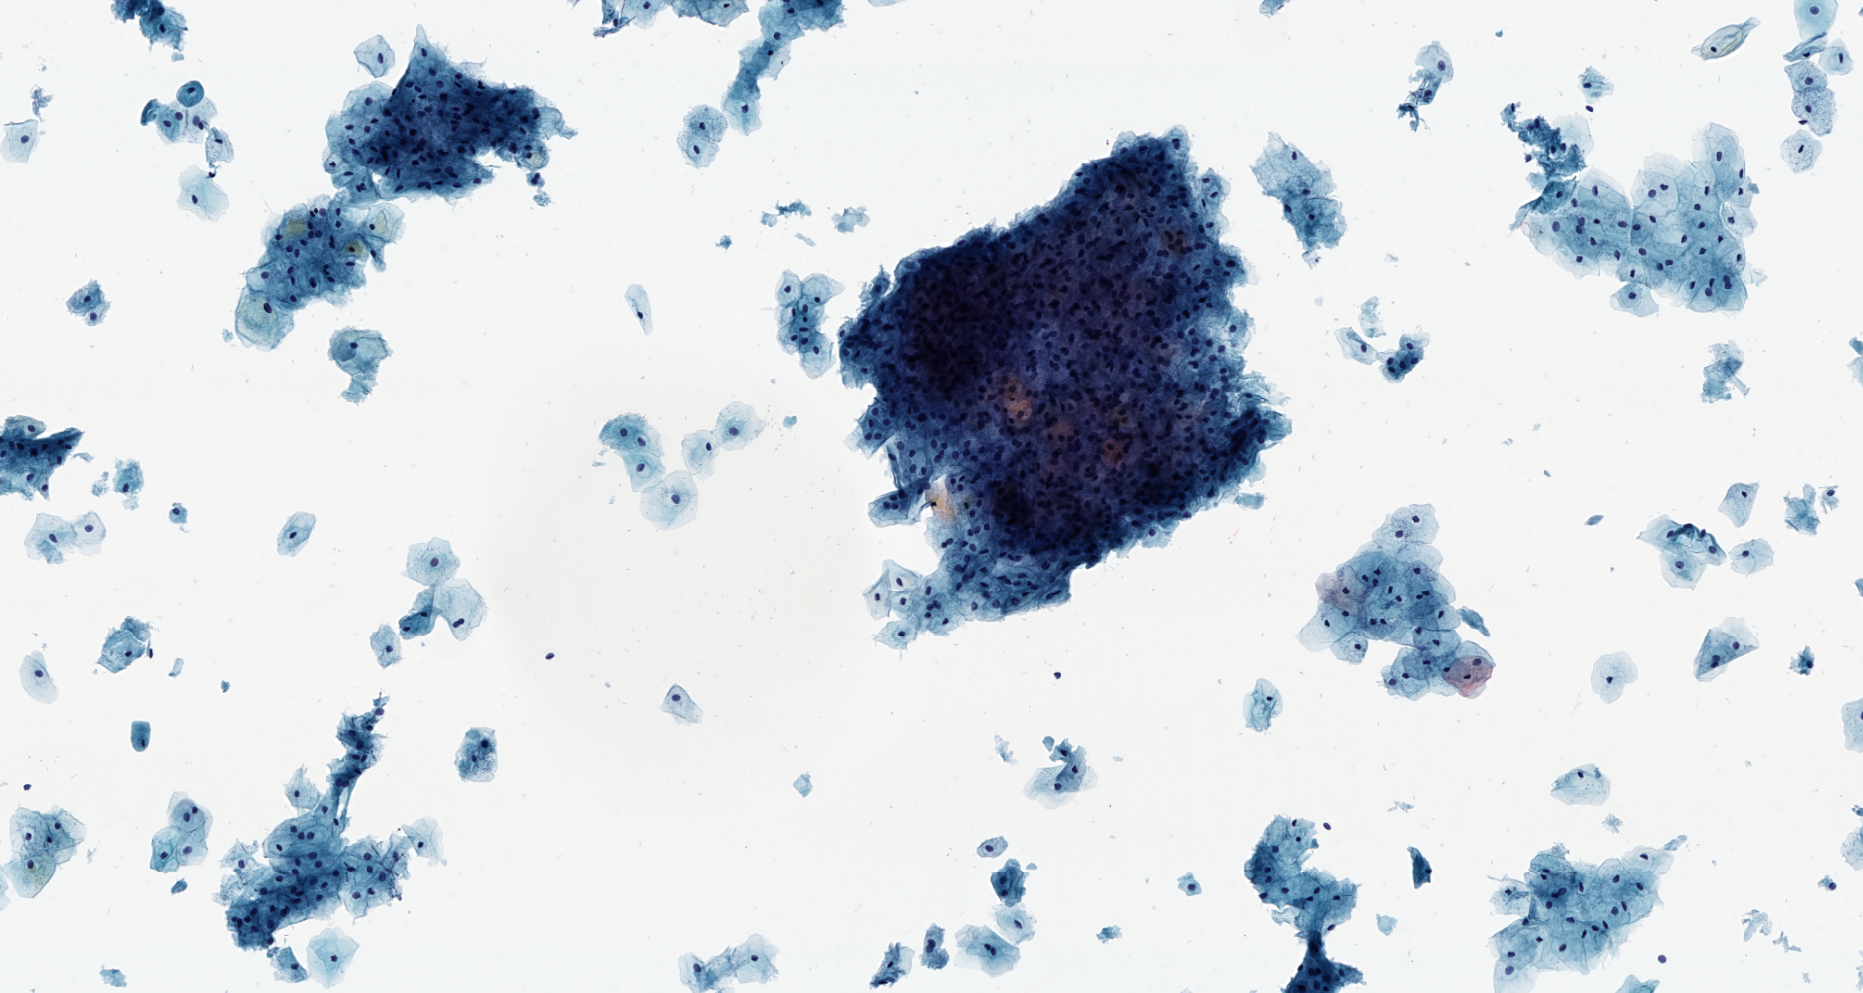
Papanicolaou-stained cervical cytology.
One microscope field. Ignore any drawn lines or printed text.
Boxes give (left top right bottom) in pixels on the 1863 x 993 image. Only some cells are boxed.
1. Candida spp.: (245 681 427 952)
2. Superficial squamous cell(s): (575 357 788 550)
3. Candida spp.: (594 1 647 39)
4. Candida spp.: (1388 66 1438 119)